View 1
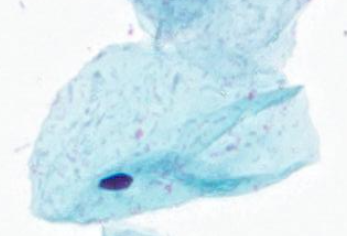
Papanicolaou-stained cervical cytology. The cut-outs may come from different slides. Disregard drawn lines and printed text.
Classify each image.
The finding here is superficial squamous cell(s).
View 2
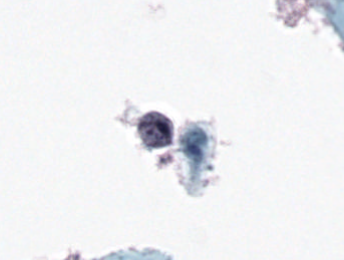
Trichomonas vaginalis. Category: organism.
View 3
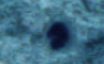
Polymorphonuclear neutrophil(s).
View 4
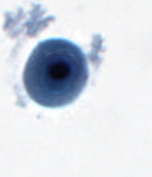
Interpretation: parabasal cell(s).
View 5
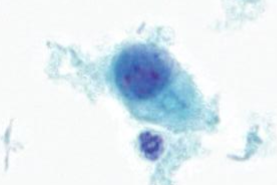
The finding here is atypical glandular cells, favor neoplastic (AGC-FN).
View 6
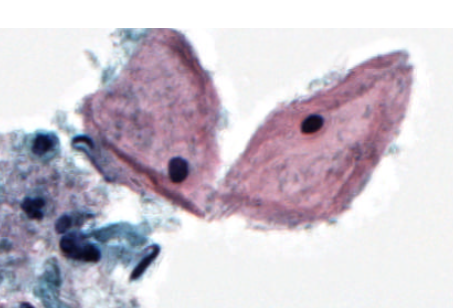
Superficial squamous cell(s).